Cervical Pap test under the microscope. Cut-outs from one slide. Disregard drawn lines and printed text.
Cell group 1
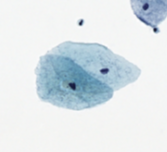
Finding: superficial squamous cell(s)
Category: normal cellular component
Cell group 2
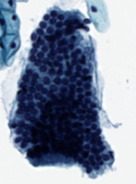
Finding: endocervical cell(s)
Category: normal cellular component